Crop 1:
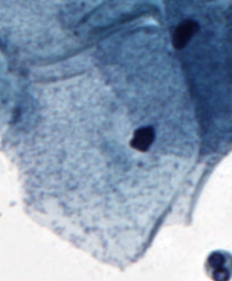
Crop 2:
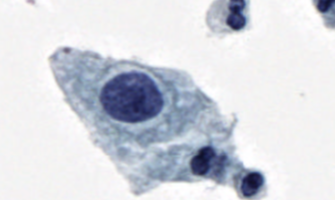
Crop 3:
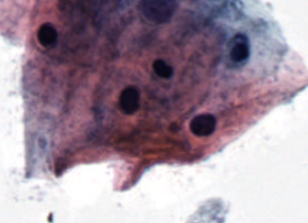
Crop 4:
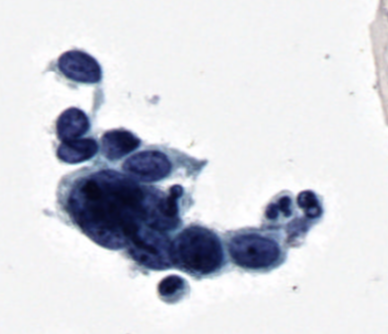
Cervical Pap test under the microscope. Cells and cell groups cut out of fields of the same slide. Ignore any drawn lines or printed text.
Crop 1: superficial squamous cell(s)
Crop 2: low-grade squamous intraepithelial lesion (LSIL)
Crop 3: superficial squamous cell(s)
Crop 4: HSIL